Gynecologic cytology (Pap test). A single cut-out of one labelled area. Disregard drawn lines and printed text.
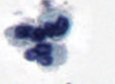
{"finding": "neutrophil(s)"}